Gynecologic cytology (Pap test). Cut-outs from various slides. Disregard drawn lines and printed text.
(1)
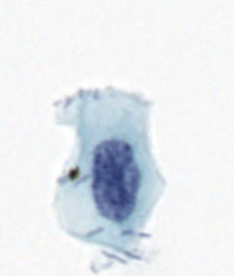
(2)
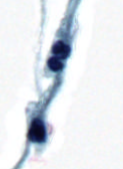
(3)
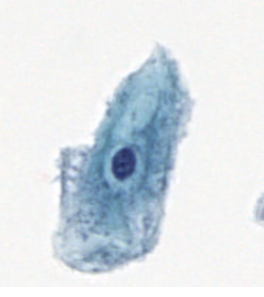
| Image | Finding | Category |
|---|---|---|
| 1 | ASC-US | epithelial cell abnormality, squamous |
| 2 | neutrophil(s) | - |
| 3 | intermediate squamous cell(s) | normal cellular component |